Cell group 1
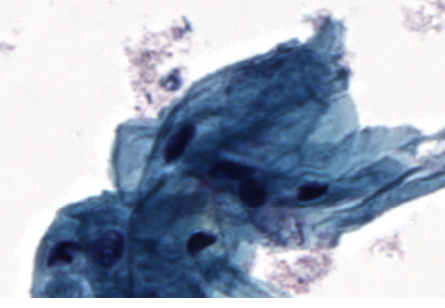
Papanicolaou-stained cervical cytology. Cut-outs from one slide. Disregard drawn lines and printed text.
Interpretation: intermediate squamous cell(s).
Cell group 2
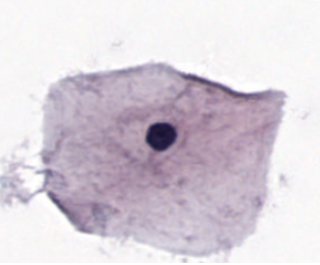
The finding here is superficial squamous cell(s).
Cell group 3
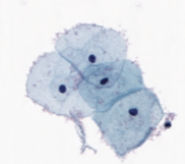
Seen here: intermediate squamous cell(s) (category: normal cellular component).
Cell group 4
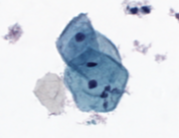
Seen here: intermediate squamous cell(s) (category: normal cellular component).
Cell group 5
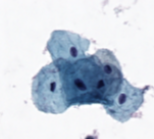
The finding here is intermediate squamous cell(s).
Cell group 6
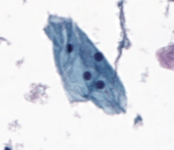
This shows intermediate squamous cell(s).